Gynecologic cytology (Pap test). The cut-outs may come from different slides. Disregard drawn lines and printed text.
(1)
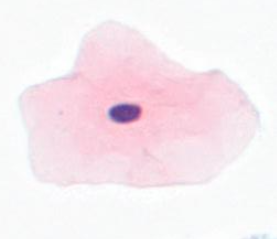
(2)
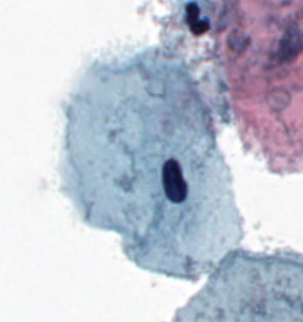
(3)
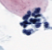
Image 1: superficial squamous cell(s)
Image 2: superficial squamous cell(s)
Image 3: polymorphonuclear neutrophil(s)